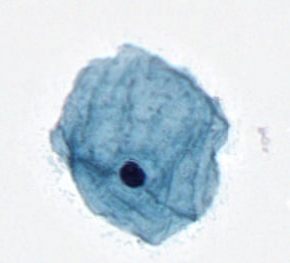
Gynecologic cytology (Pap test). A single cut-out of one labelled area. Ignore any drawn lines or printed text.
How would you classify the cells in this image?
Seen here: superficial squamous cell(s) (category: normal cellular component).